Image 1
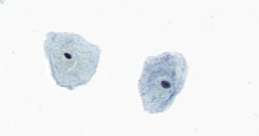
Cervical Pap test under the microscope.
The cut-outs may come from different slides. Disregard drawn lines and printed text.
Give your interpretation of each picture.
Intermediate squamous cell(s).
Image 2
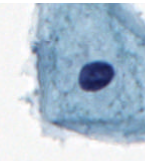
Seen here: intermediate squamous cell(s) (category: normal cellular component).
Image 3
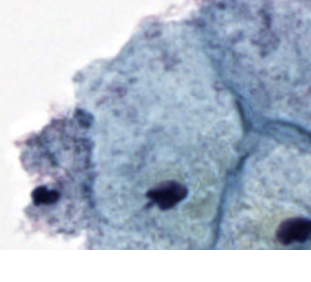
Seen here: Gardnerella vaginalis (shift in flora suggestive of bacterial vaginosis) (category: organism).
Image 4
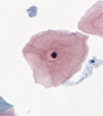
Interpretation: superficial squamous cell(s).
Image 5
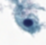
Intermediate squamous cell(s).
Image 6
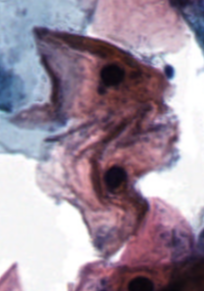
The finding here is superficial squamous cell(s).